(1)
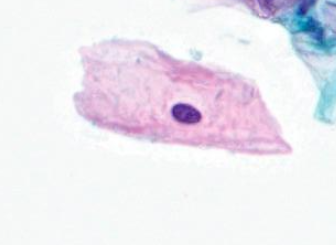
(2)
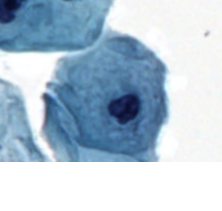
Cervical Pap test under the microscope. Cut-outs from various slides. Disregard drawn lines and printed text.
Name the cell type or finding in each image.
Image 1: superficial squamous cell(s)
Image 2: intermediate squamous cell(s)